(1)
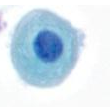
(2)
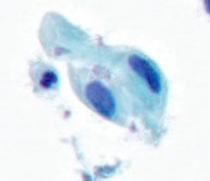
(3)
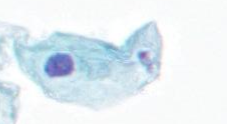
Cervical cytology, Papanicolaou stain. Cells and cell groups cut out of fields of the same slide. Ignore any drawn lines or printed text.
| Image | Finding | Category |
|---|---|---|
| 1 | squamous metaplasia | non-neoplastic finding |
| 2 | ASC-H | epithelial cell abnormality, squamous |
| 3 | intermediate squamous cell(s) | normal cellular component |